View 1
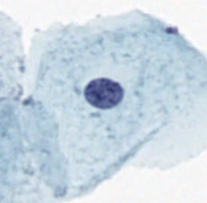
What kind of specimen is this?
Cervical Pap test under the microscope.
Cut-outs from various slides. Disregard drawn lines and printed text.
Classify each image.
Intermediate squamous cell(s). Category: normal cellular component.
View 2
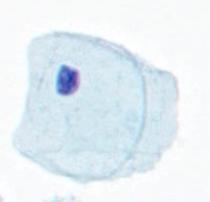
Interpretation: intermediate squamous cell(s).
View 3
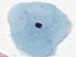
This shows superficial squamous cell(s).
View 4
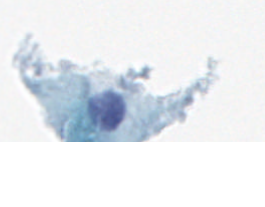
Parabasal cell(s). Category: normal cellular component.
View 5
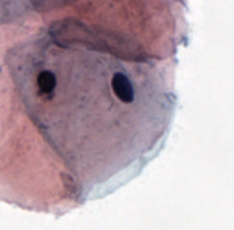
Interpretation: superficial squamous cell(s).
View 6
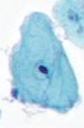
Intermediate squamous cell(s). Category: normal cellular component.